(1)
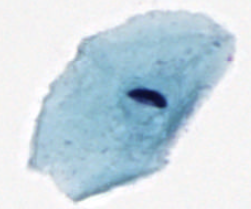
Pap test, light microscopy.
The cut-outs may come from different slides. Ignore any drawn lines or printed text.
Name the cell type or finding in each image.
This shows intermediate squamous cell(s).
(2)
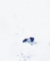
Interpretation: polymorphonuclear neutrophil(s).
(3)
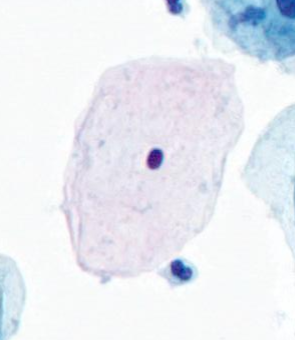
Read as superficial squamous cell(s).
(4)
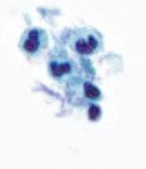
Read as polymorphonuclear neutrophil(s).
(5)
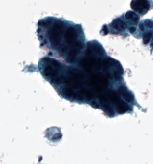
Interpretation: high-grade squamous intraepithelial lesion (HSIL).